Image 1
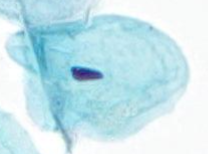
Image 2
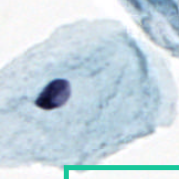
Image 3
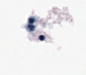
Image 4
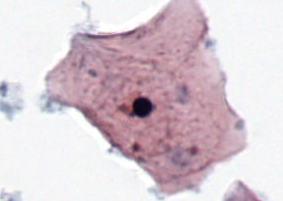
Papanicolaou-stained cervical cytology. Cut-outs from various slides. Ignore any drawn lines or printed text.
{"image_1": "intermediate squamous cell(s)", "image_2": "superficial squamous cell(s)", "image_3": "neutrophil(s)", "image_4": "superficial squamous cell(s)"}